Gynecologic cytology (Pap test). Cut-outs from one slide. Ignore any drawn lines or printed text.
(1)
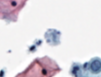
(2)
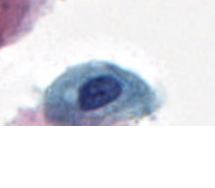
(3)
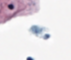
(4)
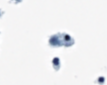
Image 1: Trichomonas vaginalis
Image 2: parabasal cell(s)
Image 3: Trichomonas vaginalis
Image 4: Trichomonas vaginalis